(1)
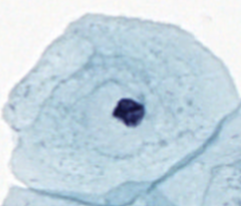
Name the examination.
Pap test, light microscopy.
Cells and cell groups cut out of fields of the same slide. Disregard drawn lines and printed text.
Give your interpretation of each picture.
Intermediate squamous cell(s).
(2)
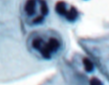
This shows neutrophil(s).
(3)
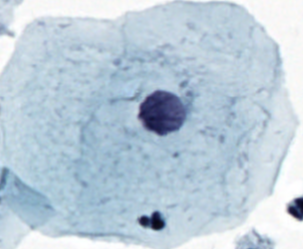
Interpretation: superficial squamous cell(s).
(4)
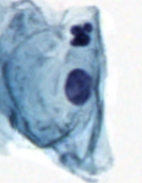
This shows intermediate squamous cell(s).
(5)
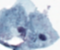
The finding here is intermediate squamous cell(s).
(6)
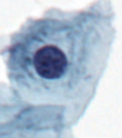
The finding here is intermediate squamous cell(s).